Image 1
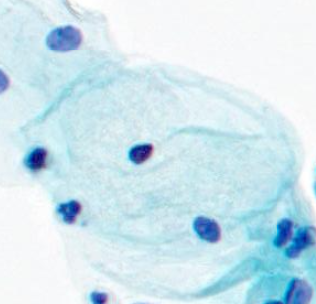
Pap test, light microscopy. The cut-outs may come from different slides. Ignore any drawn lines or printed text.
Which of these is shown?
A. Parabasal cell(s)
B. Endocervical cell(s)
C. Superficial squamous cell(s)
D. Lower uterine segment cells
C. Superficial squamous cell(s)
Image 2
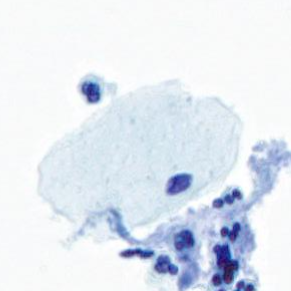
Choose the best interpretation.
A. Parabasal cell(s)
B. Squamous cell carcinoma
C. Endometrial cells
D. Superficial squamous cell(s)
D. Superficial squamous cell(s)